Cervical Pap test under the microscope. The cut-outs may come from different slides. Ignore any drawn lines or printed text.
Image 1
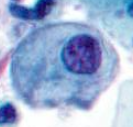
ASC-H.
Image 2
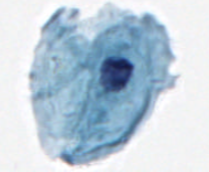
Intermediate squamous cell(s).
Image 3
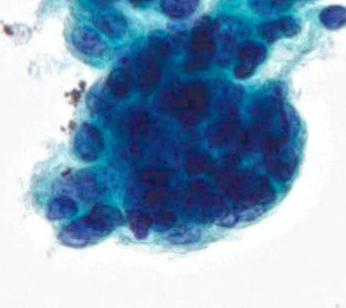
Interpretation: HSIL.
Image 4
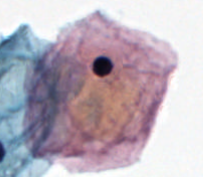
This shows superficial squamous cell(s).
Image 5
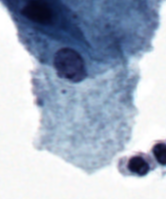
This shows intermediate squamous cell(s).
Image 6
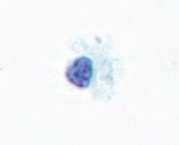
Interpretation: histiocyte(s).